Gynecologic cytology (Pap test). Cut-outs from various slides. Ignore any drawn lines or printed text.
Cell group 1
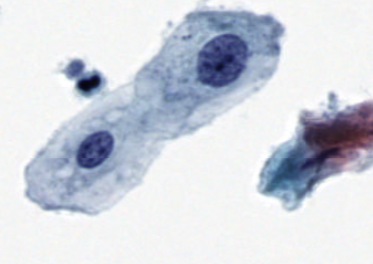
Squamous metaplasia.
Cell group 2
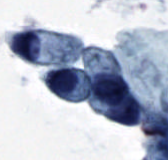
This shows endocervical glandular cell(s).